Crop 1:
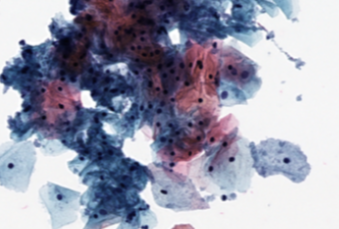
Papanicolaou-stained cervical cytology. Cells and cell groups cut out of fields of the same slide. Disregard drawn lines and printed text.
{"finding": "Gardnerella vaginalis", "category": "organism"}
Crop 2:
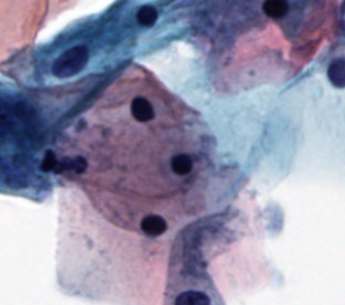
{"finding": "Gardnerella vaginalis", "category": "organism"}
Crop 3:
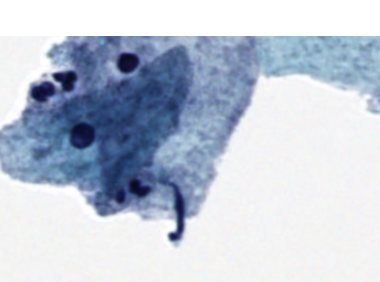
{"finding": "Gardnerella vaginalis", "category": "organism"}
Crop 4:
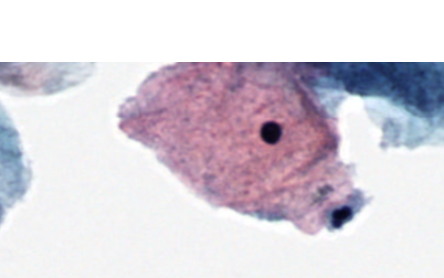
{"finding": "Gardnerella vaginalis", "category": "organism"}
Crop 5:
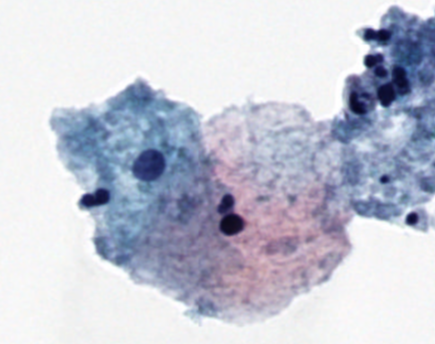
{"finding": "Gardnerella vaginalis", "category": "organism"}
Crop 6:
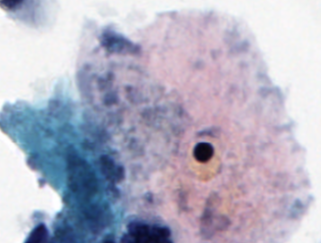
{"finding": "Gardnerella vaginalis", "category": "organism"}
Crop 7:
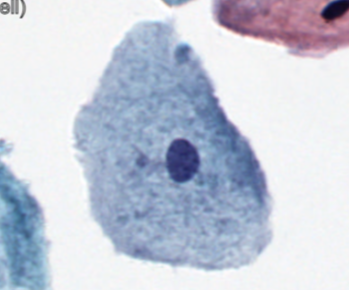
{"finding": "intermediate squamous cell(s)", "category": "normal cellular component"}
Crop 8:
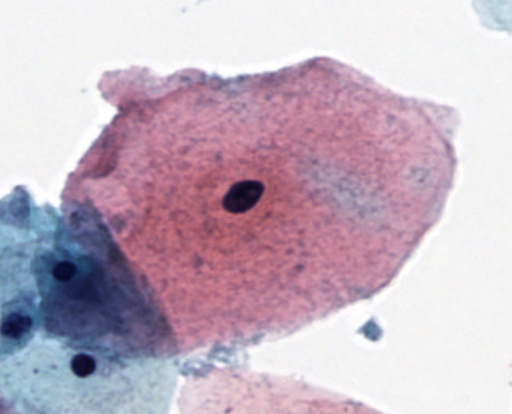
{"finding": "superficial squamous cell(s)", "category": "normal cellular component"}